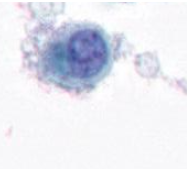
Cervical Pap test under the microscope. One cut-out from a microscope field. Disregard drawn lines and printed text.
{"finding": "atypical endocervical cells, favor neoplastic", "category": "epithelial cell abnormality, glandular"}